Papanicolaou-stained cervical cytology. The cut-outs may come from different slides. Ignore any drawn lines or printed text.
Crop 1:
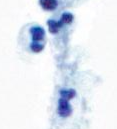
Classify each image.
Interpretation: polymorphonuclear neutrophil(s).
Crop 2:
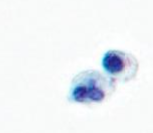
Read as polymorphonuclear neutrophil(s).
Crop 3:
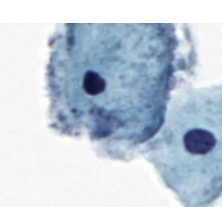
Read as intermediate squamous cell(s).
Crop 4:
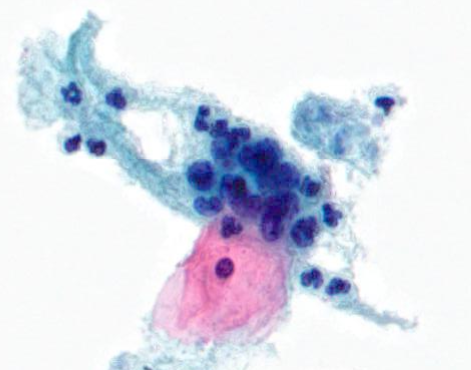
Read as Leptothrix vaginalis.
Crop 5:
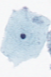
Superficial squamous cell(s).
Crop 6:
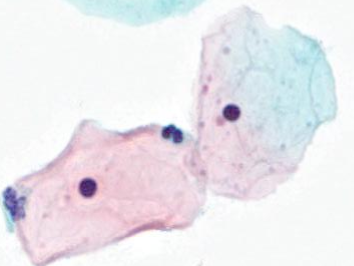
Read as superficial squamous cell(s).